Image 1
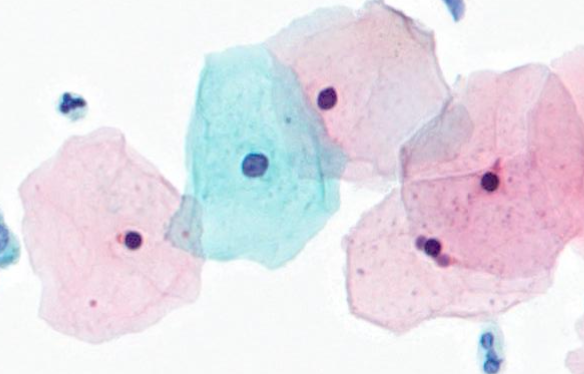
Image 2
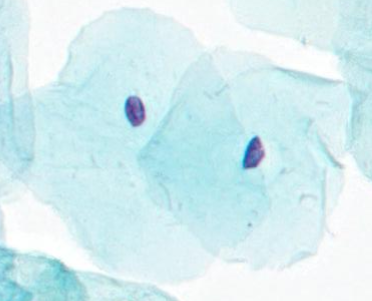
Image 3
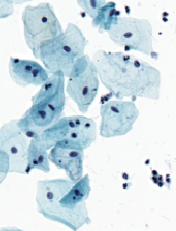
Gynecologic cytology (Pap test).
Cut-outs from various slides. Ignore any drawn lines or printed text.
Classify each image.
Image 1: superficial squamous cell(s)
Image 2: intermediate squamous cell(s)
Image 3: intermediate squamous cell(s)